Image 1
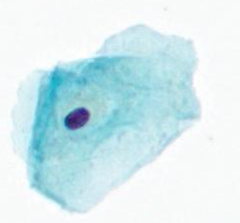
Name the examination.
Pap test, light microscopy.
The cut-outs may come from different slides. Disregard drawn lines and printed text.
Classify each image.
Superficial squamous cell(s).
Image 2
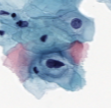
Read as low-grade squamous intraepithelial lesion (LSIL).
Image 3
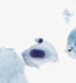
Interpretation: low-grade squamous intraepithelial lesion (LSIL).
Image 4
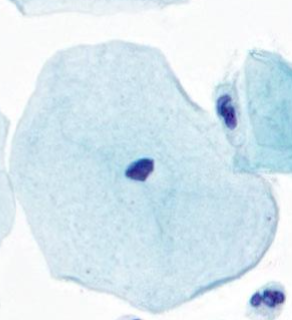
The finding here is superficial squamous cell(s).
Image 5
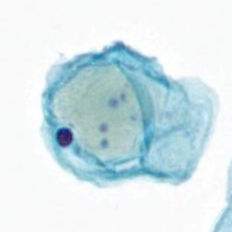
The finding here is superficial squamous cell(s).
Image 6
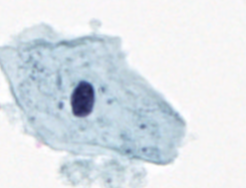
The finding here is intermediate squamous cell(s).